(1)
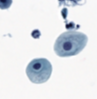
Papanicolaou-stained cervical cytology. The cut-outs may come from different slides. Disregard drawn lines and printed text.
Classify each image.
The finding here is squamous metaplasia.
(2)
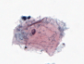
Interpretation: superficial squamous cell(s).